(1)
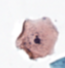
Gynecologic cytology (Pap test).
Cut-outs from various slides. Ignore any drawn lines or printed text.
The finding here is superficial squamous cell(s).
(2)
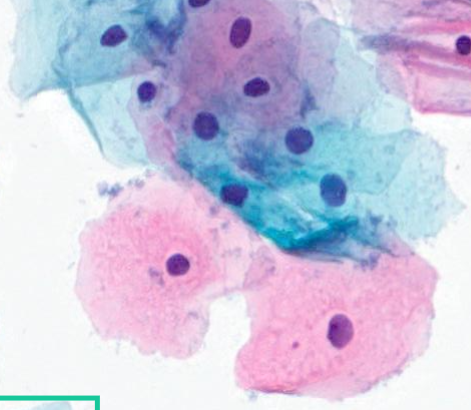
Seen here: superficial squamous cell(s) (category: normal cellular component).
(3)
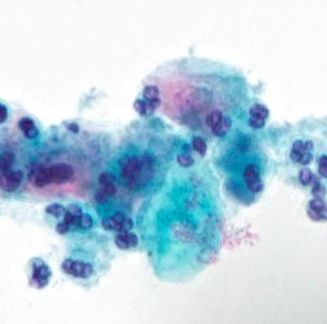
The finding here is polymorphonuclear neutrophil(s).
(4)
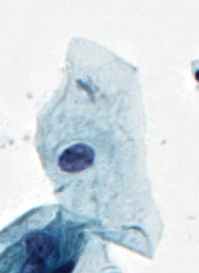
Seen here: intermediate squamous cell(s) (category: normal cellular component).
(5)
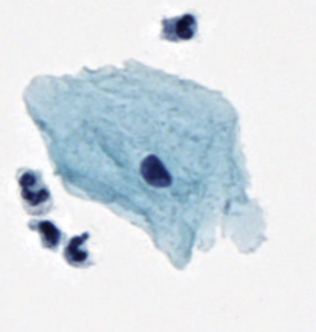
Read as intermediate squamous cell(s).
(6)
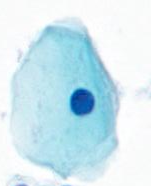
Intermediate squamous cell(s).